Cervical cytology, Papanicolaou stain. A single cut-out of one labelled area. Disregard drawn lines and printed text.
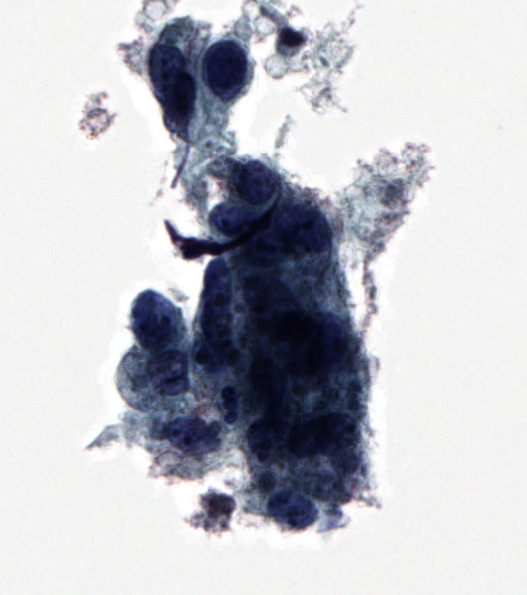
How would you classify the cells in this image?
Interpretation: high-grade squamous intraepithelial lesion (HSIL).